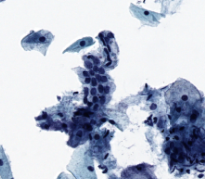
Cervical cytology, Papanicolaou stain.
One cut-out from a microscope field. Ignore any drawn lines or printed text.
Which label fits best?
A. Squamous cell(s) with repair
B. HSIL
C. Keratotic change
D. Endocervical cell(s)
D. Endocervical cell(s)